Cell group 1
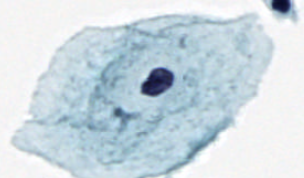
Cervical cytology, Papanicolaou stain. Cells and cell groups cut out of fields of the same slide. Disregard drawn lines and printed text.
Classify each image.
The finding here is intermediate squamous cell(s).
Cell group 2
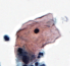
Interpretation: superficial squamous cell(s).
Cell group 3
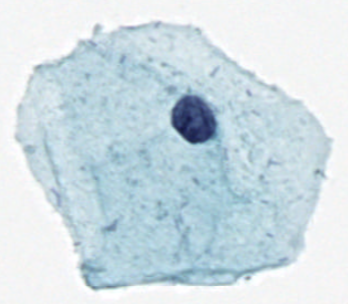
Interpretation: intermediate squamous cell(s).
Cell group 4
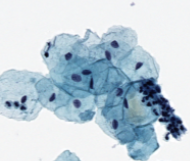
The finding here is intermediate squamous cell(s).
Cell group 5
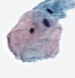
Seen here: superficial squamous cell(s) (category: normal cellular component).